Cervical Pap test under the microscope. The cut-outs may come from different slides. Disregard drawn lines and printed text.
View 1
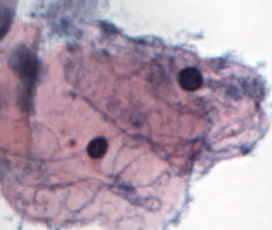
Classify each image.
Seen here: superficial squamous cell(s) (category: normal cellular component).
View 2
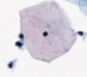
Interpretation: superficial squamous cell(s).
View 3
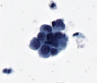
The finding here is atypical glandular cells, favor neoplastic (AGC-FN).
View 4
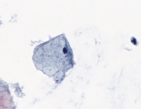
Interpretation: Gardnerella vaginalis.